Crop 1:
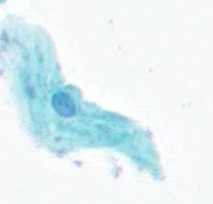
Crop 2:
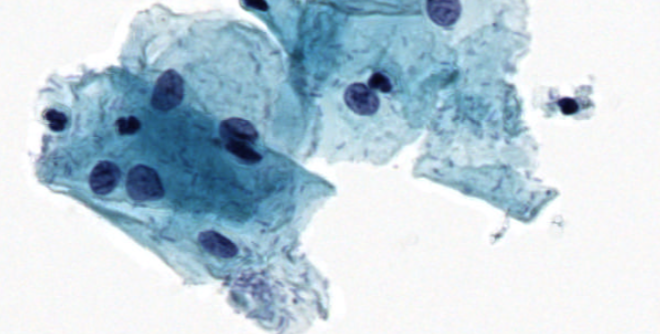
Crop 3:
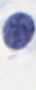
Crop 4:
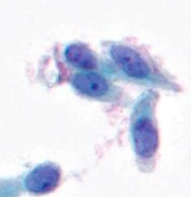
Cervical cytology, Papanicolaou stain.
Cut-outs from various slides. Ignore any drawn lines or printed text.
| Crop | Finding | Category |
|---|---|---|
| 1 | intermediate squamous cell(s) | normal cellular component |
| 2 | intermediate squamous cell(s) | normal cellular component |
| 3 | lymphocyte(s) | - |
| 4 | high-grade squamous intraepithelial lesion (HSIL) | epithelial cell abnormality, squamous |